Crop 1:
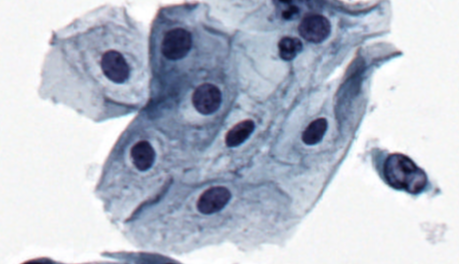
Pap test, light microscopy.
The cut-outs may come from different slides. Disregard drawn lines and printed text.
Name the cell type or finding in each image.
The finding here is intermediate squamous cell(s).
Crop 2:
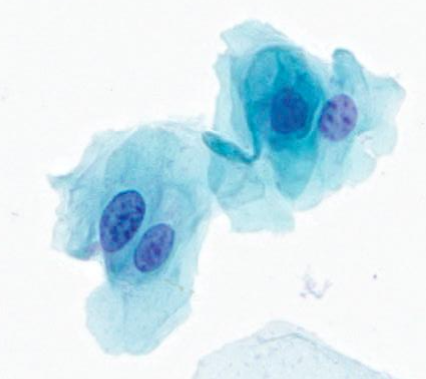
Interpretation: atypical squamous cells of undetermined significance (ASC-US).
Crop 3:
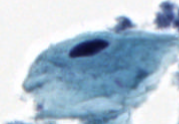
Intermediate squamous cell(s).
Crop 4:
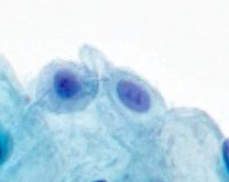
Seen here: squamous metaplasia (category: non-neoplastic finding).
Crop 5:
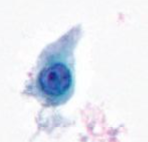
The finding here is high-grade squamous intraepithelial lesion (HSIL).
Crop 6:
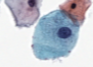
Intermediate squamous cell(s).
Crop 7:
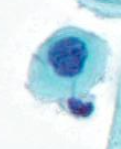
Read as ASC-H.
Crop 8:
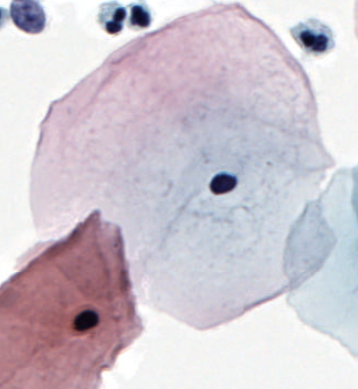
Read as superficial squamous cell(s).